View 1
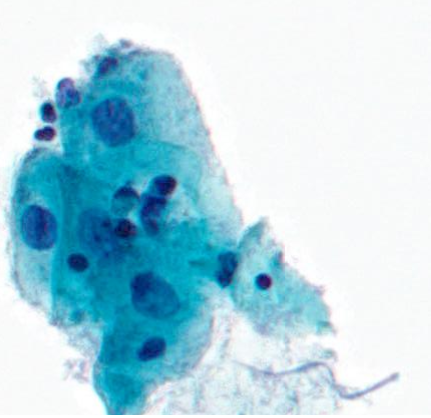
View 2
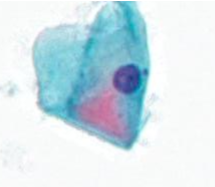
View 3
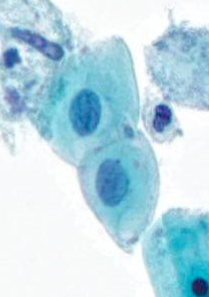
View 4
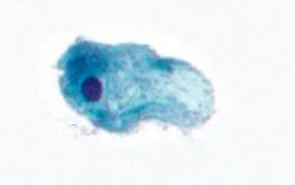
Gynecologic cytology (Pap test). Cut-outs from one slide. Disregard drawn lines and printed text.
View 1: squamous metaplasia
View 2: intermediate squamous cell(s)
View 3: squamous metaplasia
View 4: shift in flora suggestive of bacterial vaginosis